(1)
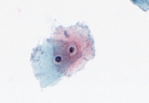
Papanicolaou-stained cervical cytology.
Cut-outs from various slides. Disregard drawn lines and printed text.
This shows squamous cell(s) with a perinuclear halo.
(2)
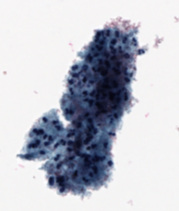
The finding here is neutrophil(s).
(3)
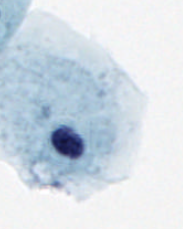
Interpretation: intermediate squamous cell(s).
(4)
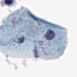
The finding here is intermediate squamous cell(s).
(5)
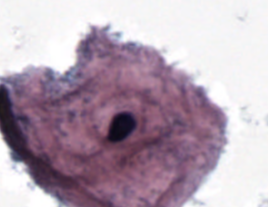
Seen here: superficial squamous cell(s) (category: normal cellular component).